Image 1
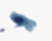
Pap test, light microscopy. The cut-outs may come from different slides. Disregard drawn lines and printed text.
Finding: squamous metaplasia
Category: non-neoplastic finding
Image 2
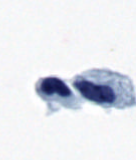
Finding: polymorphonuclear neutrophil(s)